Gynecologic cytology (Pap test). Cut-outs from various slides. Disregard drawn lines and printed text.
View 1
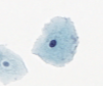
Interpretation: superficial squamous cell(s).
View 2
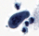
Read as atypical squamous cells, cannot exclude HSIL (ASC-H).
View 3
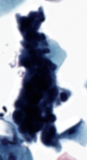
The finding here is endocervical glandular cell(s).
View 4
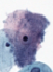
Shift in flora suggestive of bacterial vaginosis. Category: organism.
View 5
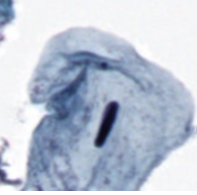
Superficial squamous cell(s). Category: normal cellular component.
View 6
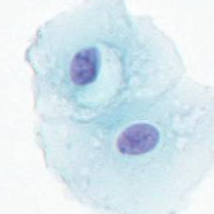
Intermediate squamous cell(s). Category: normal cellular component.